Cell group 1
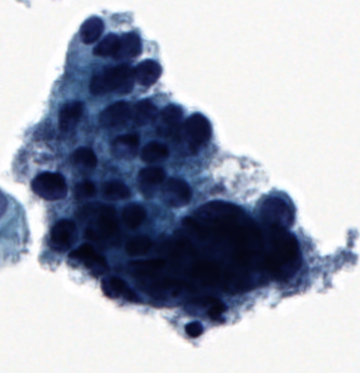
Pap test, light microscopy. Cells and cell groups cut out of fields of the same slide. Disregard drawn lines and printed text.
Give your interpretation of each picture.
This shows ASC-H.
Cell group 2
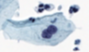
Seen here: atypical squamous cells of undetermined significance (ASC-US) (category: epithelial cell abnormality, squamous).
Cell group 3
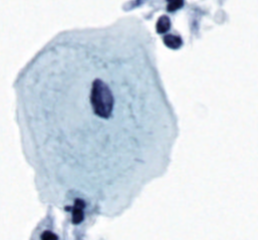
Read as intermediate squamous cell(s).
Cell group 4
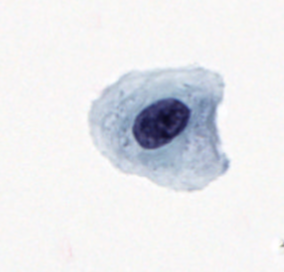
The finding here is atypical squamous cells of undetermined significance (ASC-US).